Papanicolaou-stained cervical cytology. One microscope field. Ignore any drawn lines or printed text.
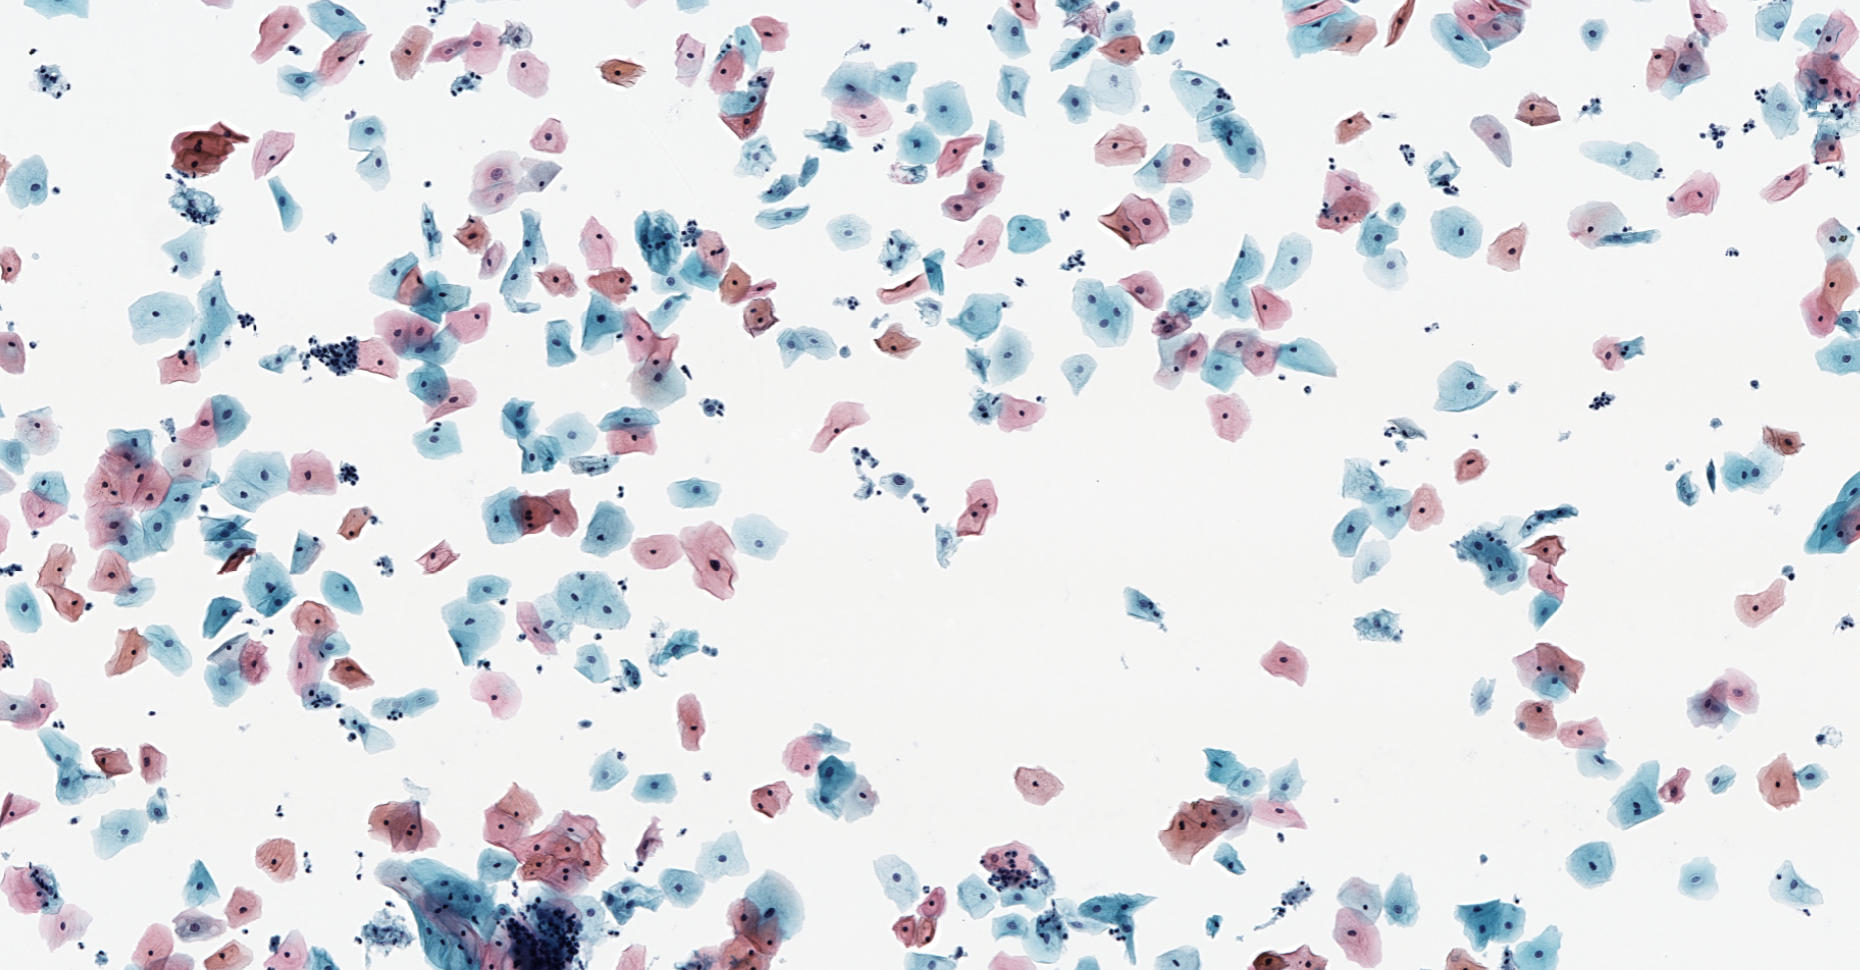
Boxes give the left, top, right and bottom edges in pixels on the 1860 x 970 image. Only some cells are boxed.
- left=799, top=387, right=1034, bottom=608: squamous cell(s) with repair